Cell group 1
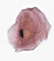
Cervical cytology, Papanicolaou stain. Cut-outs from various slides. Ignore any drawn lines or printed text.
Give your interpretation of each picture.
Interpretation: superficial squamous cell(s).
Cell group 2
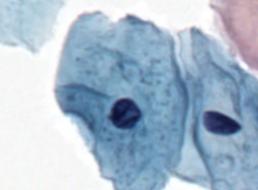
Seen here: intermediate squamous cell(s) (category: normal cellular component).
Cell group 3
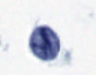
This shows lymphocyte(s).
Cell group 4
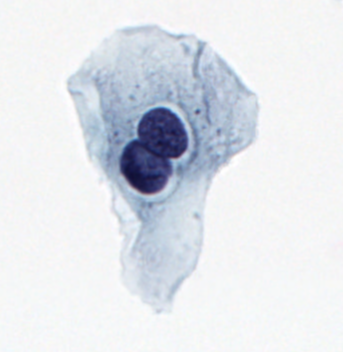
The finding here is ASC-US.
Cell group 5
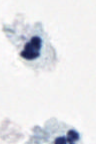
Interpretation: polymorphonuclear neutrophil(s).